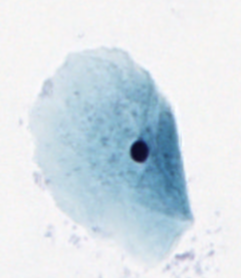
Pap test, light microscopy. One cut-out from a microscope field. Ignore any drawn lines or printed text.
This shows superficial squamous cell(s).